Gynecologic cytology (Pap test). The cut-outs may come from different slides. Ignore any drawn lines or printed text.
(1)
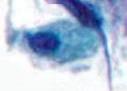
Squamous metaplasia.
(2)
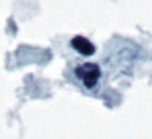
Polymorphonuclear neutrophil(s).
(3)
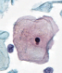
Interpretation: superficial squamous cell(s).
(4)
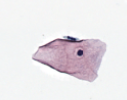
This shows superficial squamous cell(s).
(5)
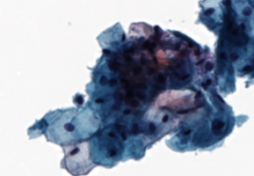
Read as shift in flora suggestive of bacterial vaginosis.